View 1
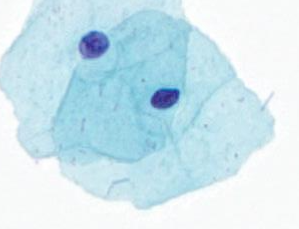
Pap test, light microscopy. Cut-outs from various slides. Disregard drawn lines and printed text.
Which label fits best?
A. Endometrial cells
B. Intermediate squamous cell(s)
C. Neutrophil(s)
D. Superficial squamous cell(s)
B. Intermediate squamous cell(s)
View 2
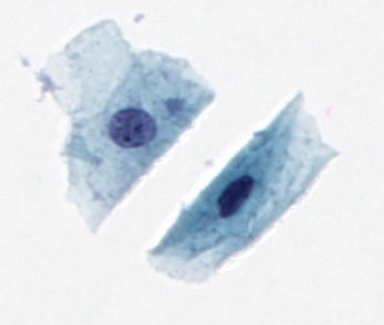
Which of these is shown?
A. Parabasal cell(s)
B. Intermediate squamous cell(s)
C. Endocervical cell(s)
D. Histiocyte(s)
B. Intermediate squamous cell(s)
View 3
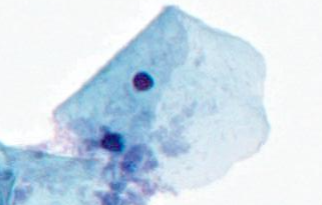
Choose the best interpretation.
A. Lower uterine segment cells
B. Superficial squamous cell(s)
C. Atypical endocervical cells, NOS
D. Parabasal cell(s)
B. Superficial squamous cell(s)